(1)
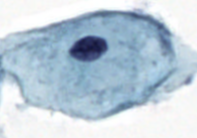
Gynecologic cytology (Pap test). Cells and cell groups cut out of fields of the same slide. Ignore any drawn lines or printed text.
The finding here is intermediate squamous cell(s).
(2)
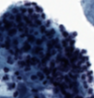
Neutrophil(s).
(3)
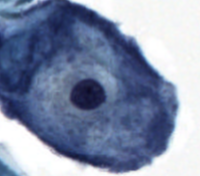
Intermediate squamous cell(s).
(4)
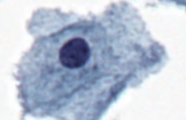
Interpretation: intermediate squamous cell(s).